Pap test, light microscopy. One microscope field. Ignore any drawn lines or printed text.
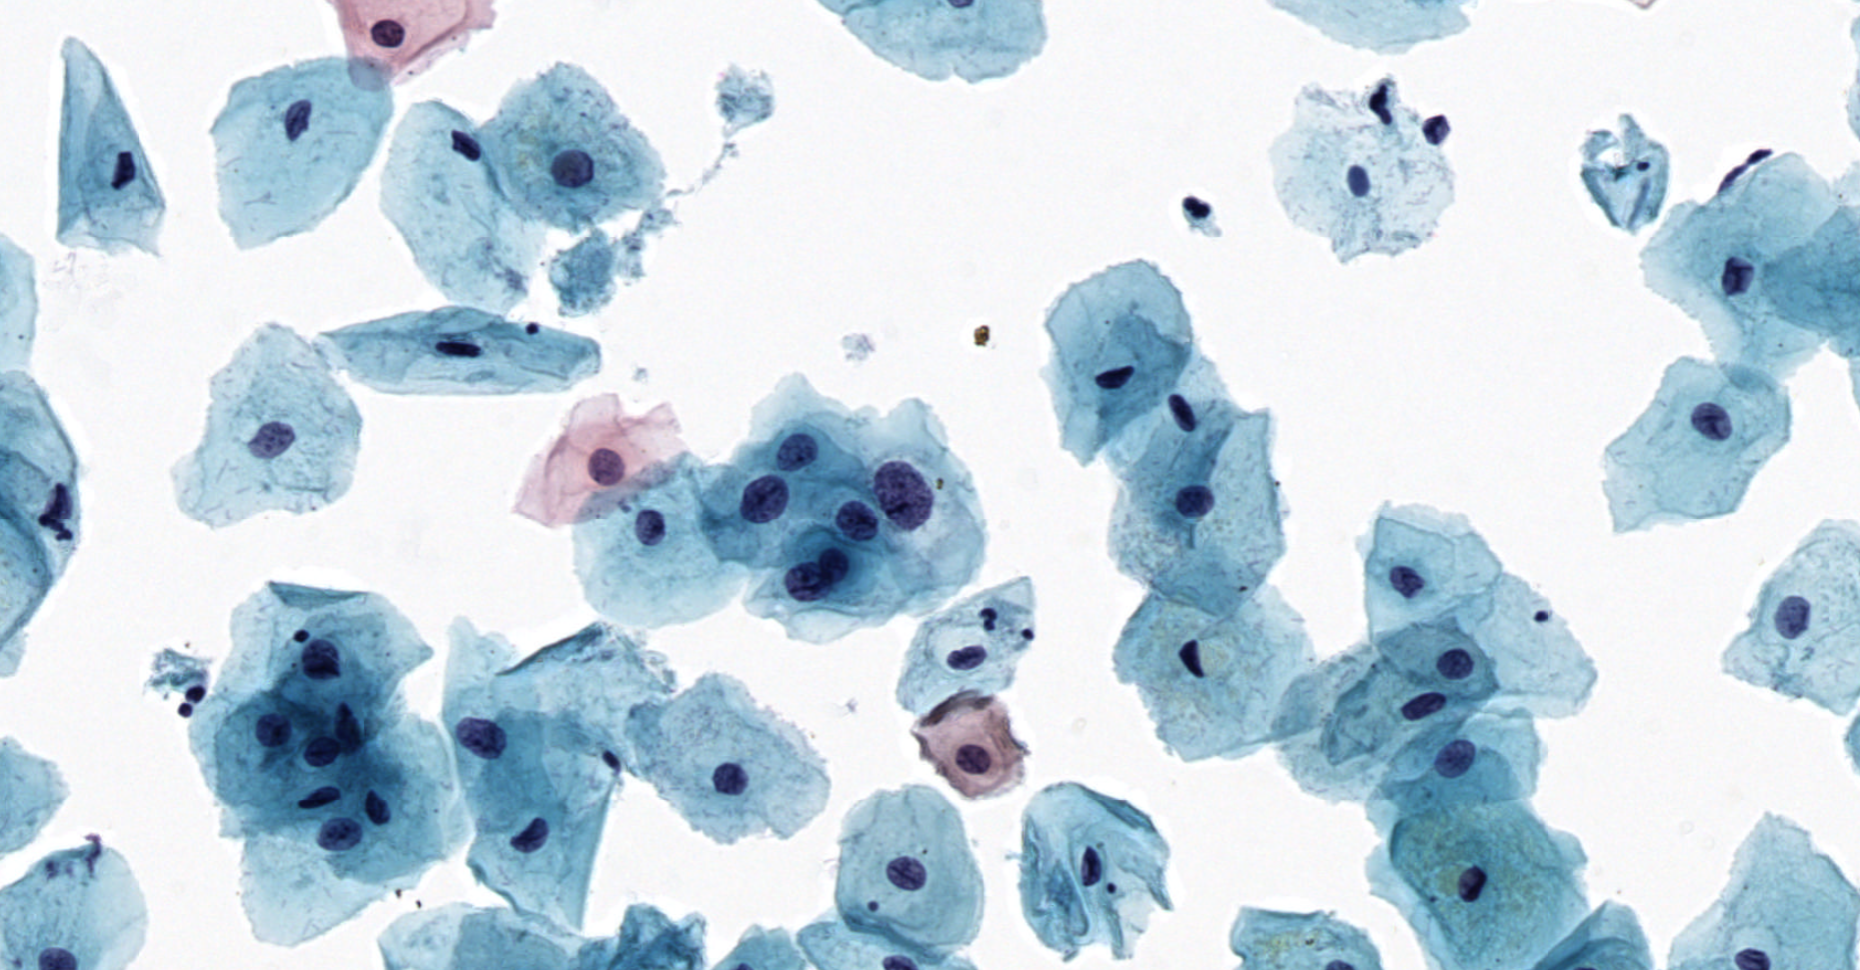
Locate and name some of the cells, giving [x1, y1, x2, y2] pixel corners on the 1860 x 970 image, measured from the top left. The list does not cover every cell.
- [638, 337, 1053, 663]: LSIL
- [699, 386, 994, 637]: atypical squamous cells of undetermined significance (ASC-US)